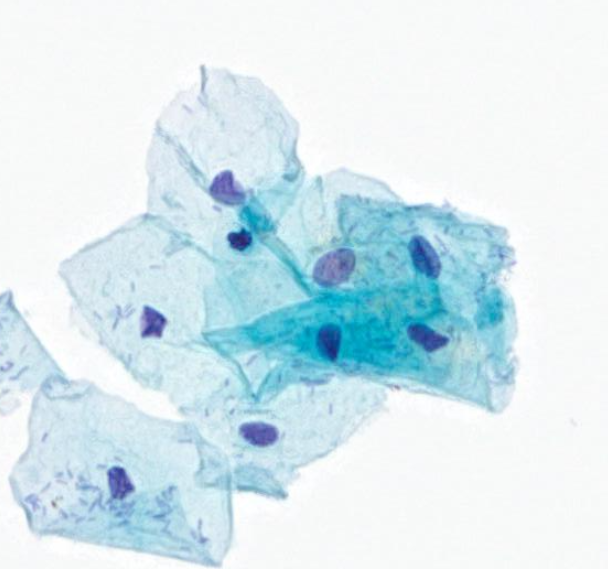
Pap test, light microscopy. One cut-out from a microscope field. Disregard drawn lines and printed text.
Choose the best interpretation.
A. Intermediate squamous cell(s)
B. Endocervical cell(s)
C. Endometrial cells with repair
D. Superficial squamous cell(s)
A. Intermediate squamous cell(s)